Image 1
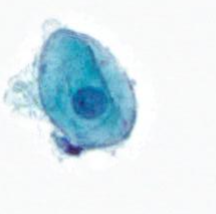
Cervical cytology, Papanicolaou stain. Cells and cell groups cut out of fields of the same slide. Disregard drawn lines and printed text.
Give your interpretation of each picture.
Interpretation: squamous metaplasia.
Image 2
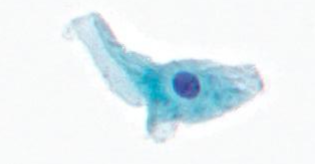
Intermediate squamous cell(s). Category: normal cellular component.
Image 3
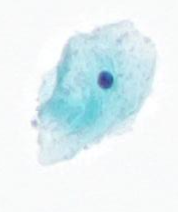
This shows superficial squamous cell(s).
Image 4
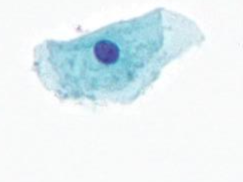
The finding here is intermediate squamous cell(s).
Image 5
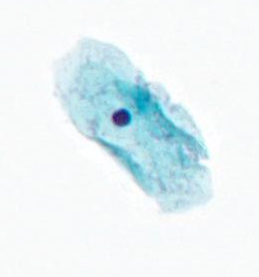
Interpretation: superficial squamous cell(s).
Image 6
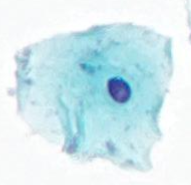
Read as intermediate squamous cell(s).
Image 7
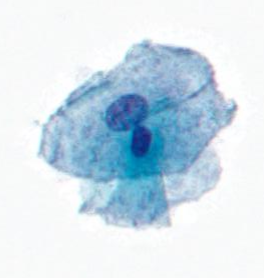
Gardnerella vaginalis.
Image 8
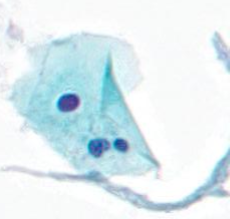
Intermediate squamous cell(s).